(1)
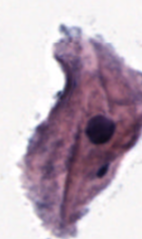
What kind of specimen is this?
Pap test, light microscopy.
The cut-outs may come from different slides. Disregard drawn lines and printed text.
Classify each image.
This shows superficial squamous cell(s).
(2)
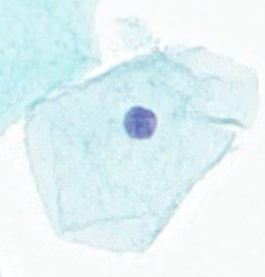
Read as intermediate squamous cell(s).
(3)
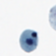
Squamous metaplasia.
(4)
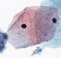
Superficial squamous cell(s). Category: normal cellular component.
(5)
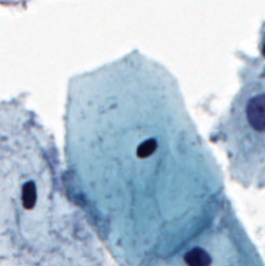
Seen here: superficial squamous cell(s) (category: normal cellular component).
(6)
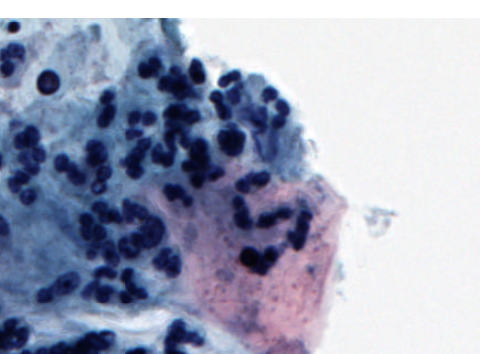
Polymorphonuclear neutrophil(s).
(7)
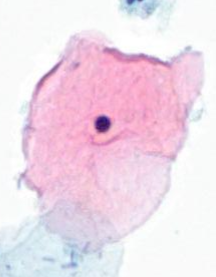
Superficial squamous cell(s).
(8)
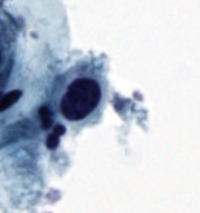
Seen here: high-grade squamous intraepithelial lesion (HSIL) (category: epithelial cell abnormality, squamous).